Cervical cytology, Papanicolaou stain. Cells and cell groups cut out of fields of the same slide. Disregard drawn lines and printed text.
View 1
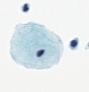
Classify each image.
This shows intermediate squamous cell(s).
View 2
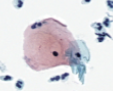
The finding here is superficial squamous cell(s).
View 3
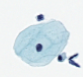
Intermediate squamous cell(s).